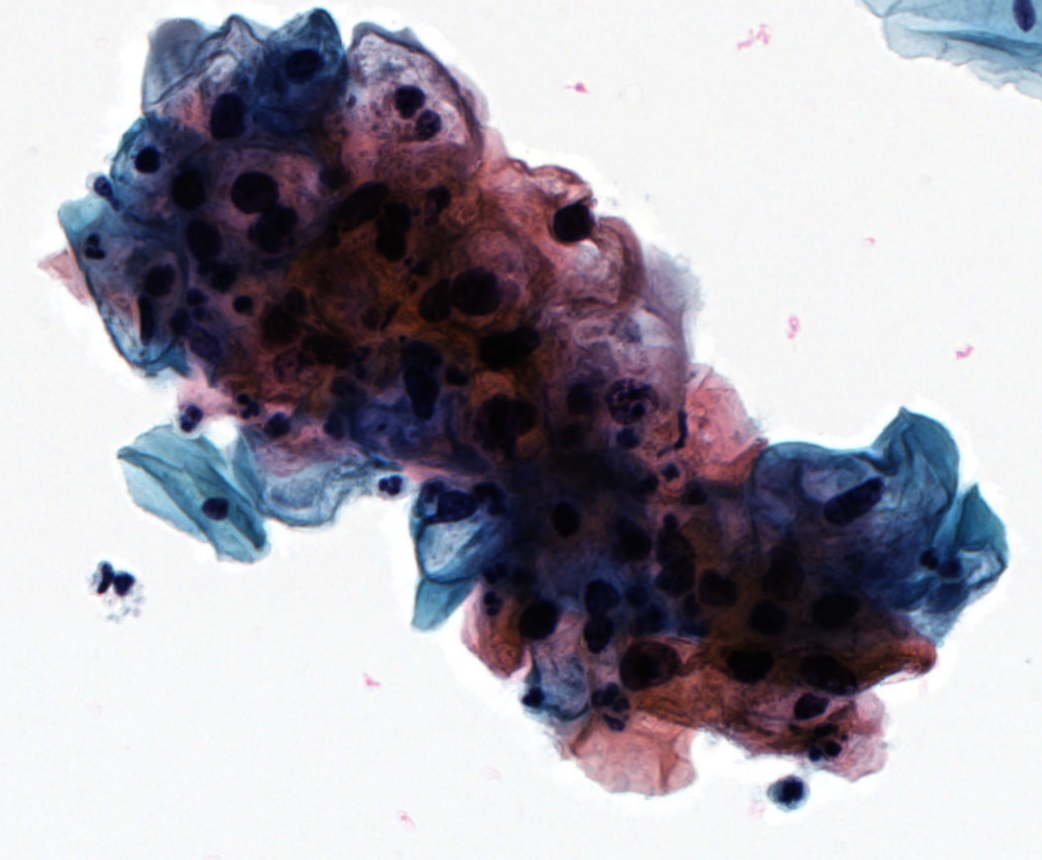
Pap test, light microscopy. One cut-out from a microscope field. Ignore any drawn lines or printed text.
LSIL.